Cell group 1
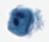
Pap test, light microscopy.
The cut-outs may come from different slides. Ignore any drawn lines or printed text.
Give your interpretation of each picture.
This shows squamous metaplasia.
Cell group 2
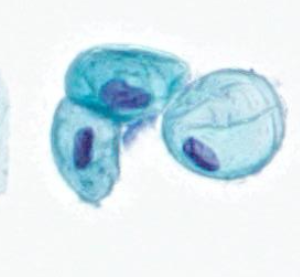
Seen here: atypical squamous cells of undetermined significance (ASC-US) (category: epithelial cell abnormality, squamous).
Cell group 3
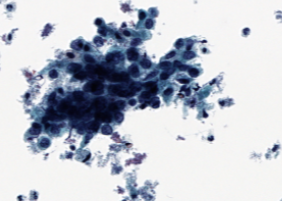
This shows squamous cell carcinoma.
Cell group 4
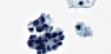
Endocervical cell(s). Category: normal cellular component.
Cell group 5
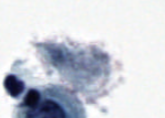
This shows Trichomonas vaginalis.
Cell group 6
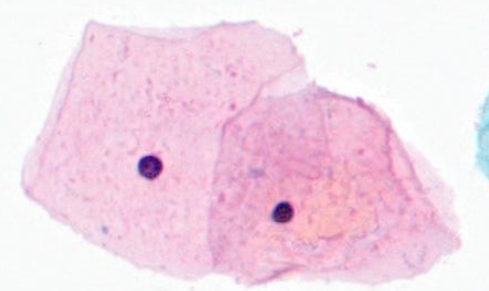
This shows superficial squamous cell(s).